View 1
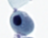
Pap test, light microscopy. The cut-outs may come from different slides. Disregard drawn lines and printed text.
Atypical squamous cells, cannot exclude HSIL (ASC-H).
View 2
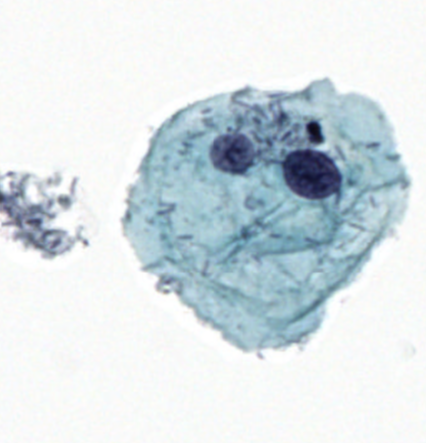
Interpretation: intermediate squamous cell(s).
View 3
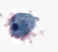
The finding here is squamous metaplasia.
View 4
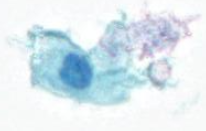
Read as squamous metaplasia.